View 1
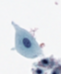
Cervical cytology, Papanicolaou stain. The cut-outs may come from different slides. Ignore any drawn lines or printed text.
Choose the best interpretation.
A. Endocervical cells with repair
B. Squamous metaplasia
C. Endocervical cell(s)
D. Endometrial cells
B. Squamous metaplasia
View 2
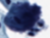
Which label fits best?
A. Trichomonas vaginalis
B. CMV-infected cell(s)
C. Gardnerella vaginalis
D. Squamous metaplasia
C. Gardnerella vaginalis
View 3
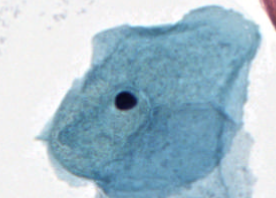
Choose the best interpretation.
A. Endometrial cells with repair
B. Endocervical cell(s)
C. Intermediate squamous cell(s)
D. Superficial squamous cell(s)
C. Intermediate squamous cell(s)